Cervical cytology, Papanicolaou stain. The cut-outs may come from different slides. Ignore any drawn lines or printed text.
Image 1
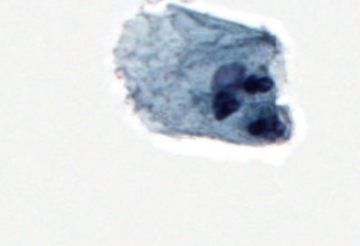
Interpretation: intermediate squamous cell(s).
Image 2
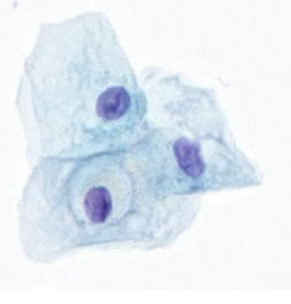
Intermediate squamous cell(s).